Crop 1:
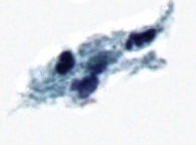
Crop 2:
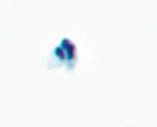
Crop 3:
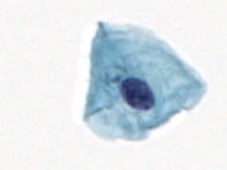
Papanicolaou-stained cervical cytology.
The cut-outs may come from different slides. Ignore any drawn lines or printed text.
Crop 1: neutrophil(s)
Crop 2: neutrophil(s)
Crop 3: intermediate squamous cell(s)